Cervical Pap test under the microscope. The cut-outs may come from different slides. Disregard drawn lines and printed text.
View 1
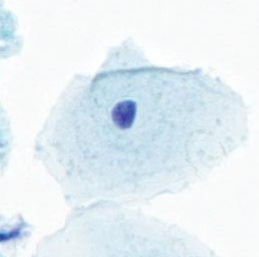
Finding: intermediate squamous cell(s)
Category: normal cellular component
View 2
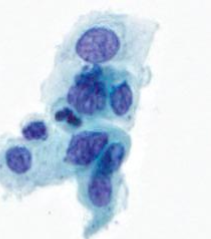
Finding: high-grade squamous intraepithelial lesion (HSIL)
Category: epithelial cell abnormality, squamous
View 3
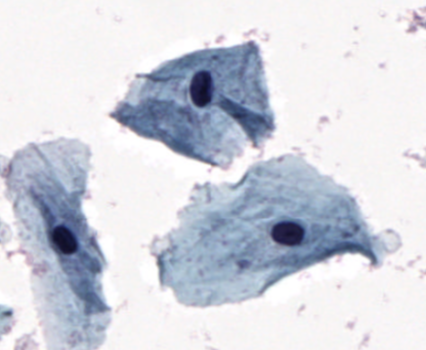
Finding: superficial squamous cell(s)
Category: normal cellular component
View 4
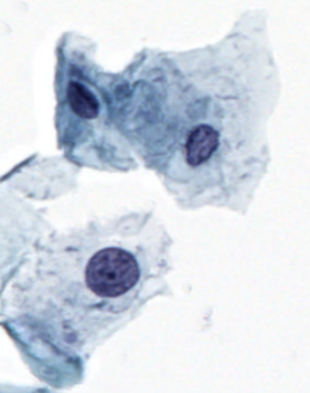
Finding: squamous cell(s) with repair
Category: non-neoplastic finding
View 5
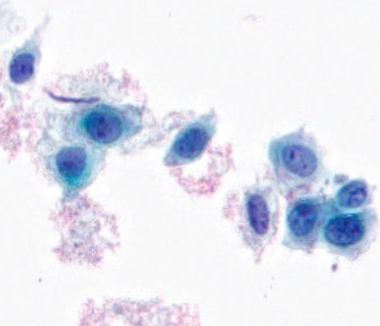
Finding: high-grade squamous intraepithelial lesion (HSIL)
Category: epithelial cell abnormality, squamous